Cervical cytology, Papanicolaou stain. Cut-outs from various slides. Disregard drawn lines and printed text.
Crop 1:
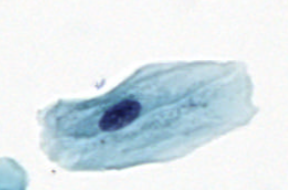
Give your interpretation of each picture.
Intermediate squamous cell(s). Category: normal cellular component.
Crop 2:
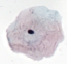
Seen here: superficial squamous cell(s) (category: normal cellular component).
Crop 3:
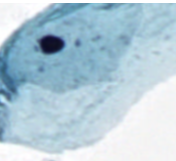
Seen here: superficial squamous cell(s) (category: normal cellular component).
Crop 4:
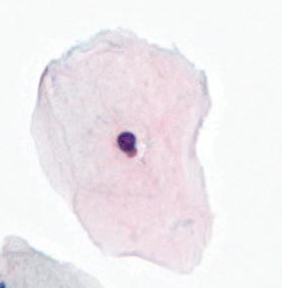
The finding here is superficial squamous cell(s).
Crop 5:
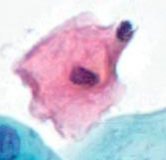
Keratotic change.